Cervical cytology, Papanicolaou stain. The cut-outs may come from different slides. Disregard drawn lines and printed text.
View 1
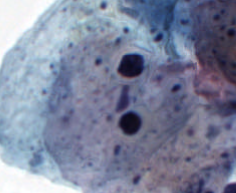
Superficial squamous cell(s).
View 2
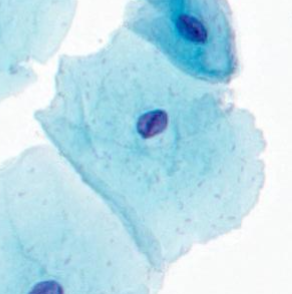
Read as intermediate squamous cell(s).
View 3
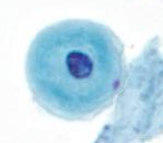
The finding here is intermediate squamous cell(s).